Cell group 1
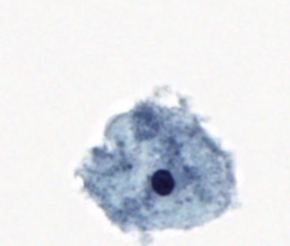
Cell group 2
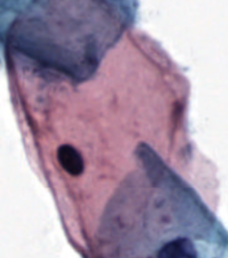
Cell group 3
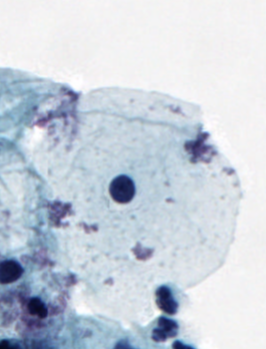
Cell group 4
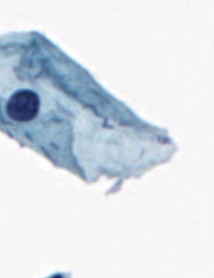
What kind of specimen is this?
Cervical cytology, Papanicolaou stain.
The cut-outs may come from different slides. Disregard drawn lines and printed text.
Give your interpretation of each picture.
Cell group 1: shift in flora suggestive of bacterial vaginosis
Cell group 2: superficial squamous cell(s)
Cell group 3: superficial squamous cell(s)
Cell group 4: intermediate squamous cell(s)